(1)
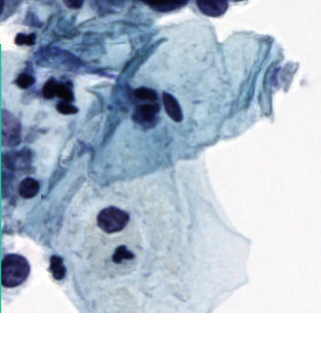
Gynecologic cytology (Pap test).
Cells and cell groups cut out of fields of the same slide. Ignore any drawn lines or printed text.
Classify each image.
Read as intermediate squamous cell(s).
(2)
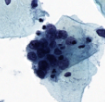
Interpretation: HSIL.
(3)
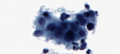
Seen here: ASC-H (category: epithelial cell abnormality, squamous).
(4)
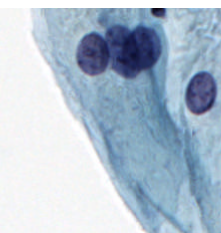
Intermediate squamous cell(s).
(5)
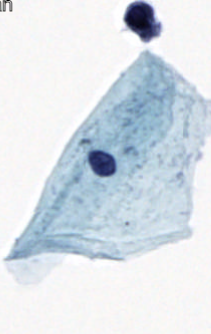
This shows intermediate squamous cell(s).
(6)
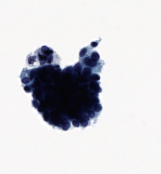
Seen here: ASC-H (category: epithelial cell abnormality, squamous).
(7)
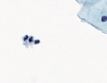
The finding here is neutrophil(s).
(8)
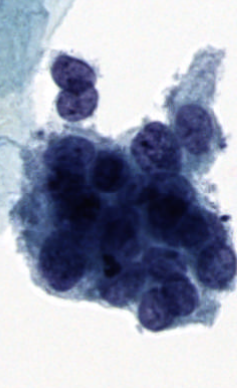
ASC-H. Category: epithelial cell abnormality, squamous.